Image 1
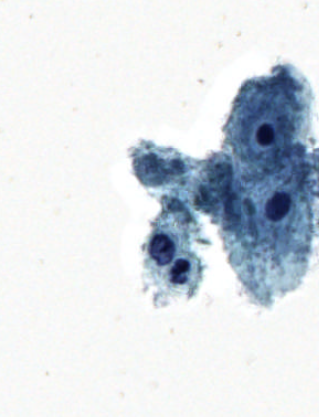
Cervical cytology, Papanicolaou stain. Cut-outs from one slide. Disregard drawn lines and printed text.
{"finding": "Gardnerella vaginalis", "category": "organism"}
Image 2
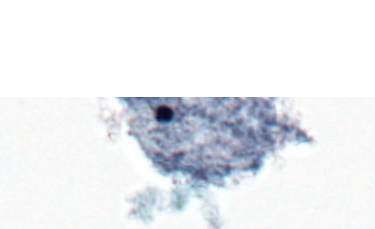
{"finding": "Gardnerella vaginalis", "category": "organism"}
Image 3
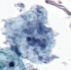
{"finding": "Gardnerella vaginalis", "category": "organism"}
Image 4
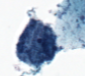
{"finding": "Gardnerella vaginalis", "category": "organism"}
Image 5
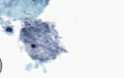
{"finding": "Gardnerella vaginalis", "category": "organism"}